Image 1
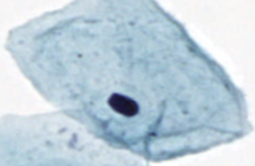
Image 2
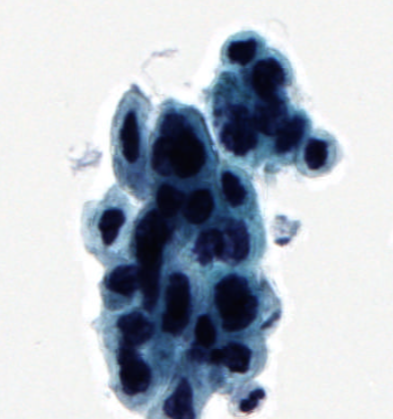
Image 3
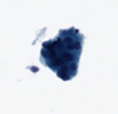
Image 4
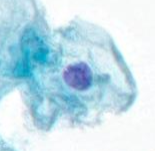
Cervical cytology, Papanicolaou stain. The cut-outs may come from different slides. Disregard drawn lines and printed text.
Image 1: superficial squamous cell(s)
Image 2: HSIL
Image 3: squamous metaplasia
Image 4: intermediate squamous cell(s)